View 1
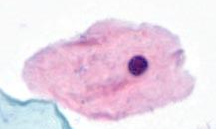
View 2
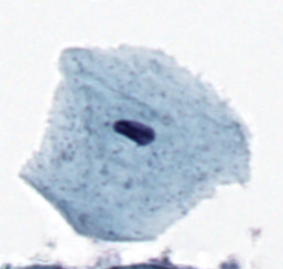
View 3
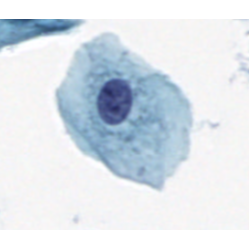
Pap test, light microscopy.
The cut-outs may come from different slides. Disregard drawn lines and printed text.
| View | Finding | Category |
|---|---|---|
| 1 | superficial squamous cell(s) | normal cellular component |
| 2 | superficial squamous cell(s) | normal cellular component |
| 3 | intermediate squamous cell(s) | normal cellular component |